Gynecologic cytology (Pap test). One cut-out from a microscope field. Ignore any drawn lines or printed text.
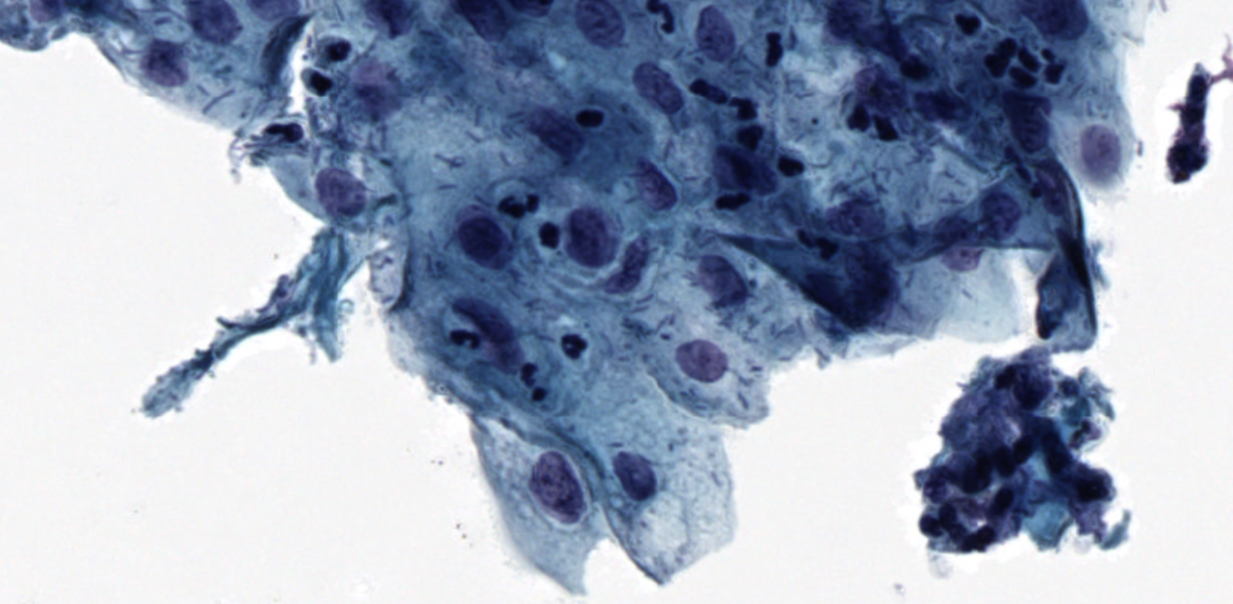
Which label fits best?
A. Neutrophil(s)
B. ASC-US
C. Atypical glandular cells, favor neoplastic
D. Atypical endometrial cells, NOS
B. ASC-US